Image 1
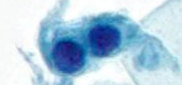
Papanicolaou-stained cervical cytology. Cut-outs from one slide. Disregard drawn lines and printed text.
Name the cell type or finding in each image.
Seen here: atypical endocervical cells, favor neoplastic (category: epithelial cell abnormality, glandular).
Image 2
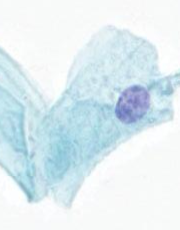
Intermediate squamous cell(s). Category: normal cellular component.
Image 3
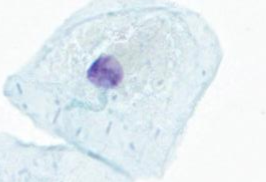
This shows intermediate squamous cell(s).
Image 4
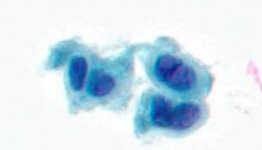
Atypical glandular cells, NOS. Category: epithelial cell abnormality, glandular.
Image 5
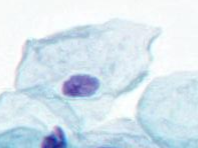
Intermediate squamous cell(s).
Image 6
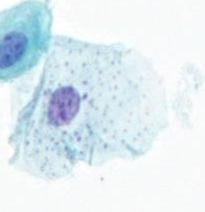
Intermediate squamous cell(s). Category: normal cellular component.